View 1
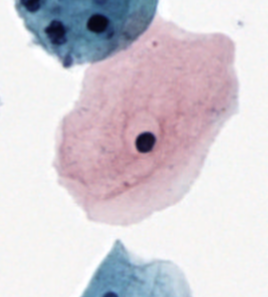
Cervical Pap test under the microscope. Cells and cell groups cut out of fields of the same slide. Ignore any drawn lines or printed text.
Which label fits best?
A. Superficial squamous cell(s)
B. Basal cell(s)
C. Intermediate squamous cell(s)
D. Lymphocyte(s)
A. Superficial squamous cell(s)
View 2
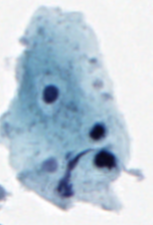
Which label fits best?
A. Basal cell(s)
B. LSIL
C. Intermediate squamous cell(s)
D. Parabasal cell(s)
C. Intermediate squamous cell(s)